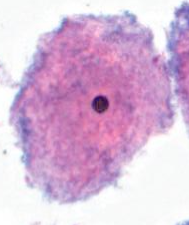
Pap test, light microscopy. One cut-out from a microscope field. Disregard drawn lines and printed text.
Interpretation: Gardnerella vaginalis.